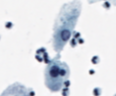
Cervical cytology, Papanicolaou stain.
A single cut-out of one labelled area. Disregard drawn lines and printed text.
{"finding": "intermediate squamous cell(s)", "category": "normal cellular component"}